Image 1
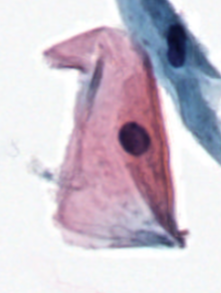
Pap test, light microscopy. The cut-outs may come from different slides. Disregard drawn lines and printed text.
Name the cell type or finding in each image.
The finding here is superficial squamous cell(s).
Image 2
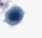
Parabasal cell(s). Category: normal cellular component.
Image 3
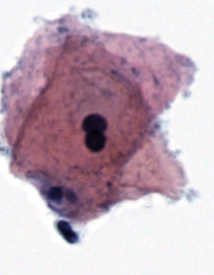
Interpretation: superficial squamous cell(s).
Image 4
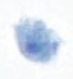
Seen here: Trichomonas vaginalis (category: organism).